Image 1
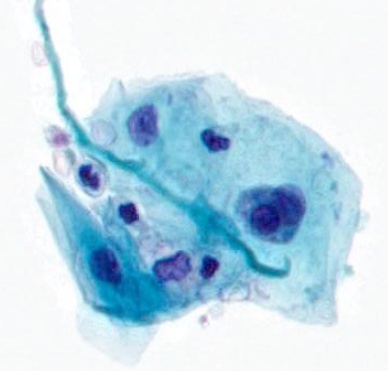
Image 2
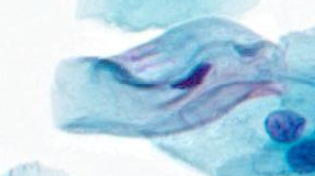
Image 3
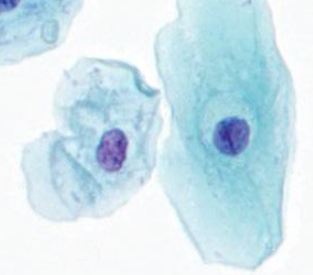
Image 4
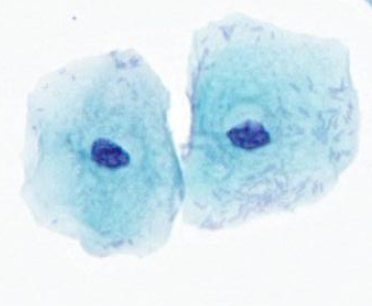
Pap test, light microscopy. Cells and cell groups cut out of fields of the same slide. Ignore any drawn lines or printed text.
Image 1: intermediate squamous cell(s)
Image 2: superficial squamous cell(s)
Image 3: intermediate squamous cell(s)
Image 4: intermediate squamous cell(s)